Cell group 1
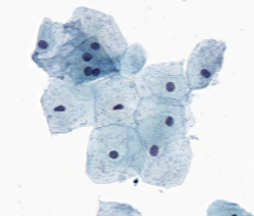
Papanicolaou-stained cervical cytology.
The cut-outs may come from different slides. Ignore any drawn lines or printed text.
{"finding": "intermediate squamous cell(s)", "category": "normal cellular component"}
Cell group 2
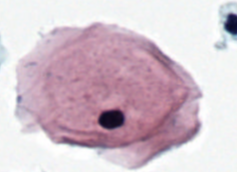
{"finding": "superficial squamous cell(s)", "category": "normal cellular component"}
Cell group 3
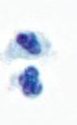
{"finding": "neutrophil(s)"}
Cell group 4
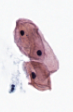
{"finding": "superficial squamous cell(s)", "category": "normal cellular component"}
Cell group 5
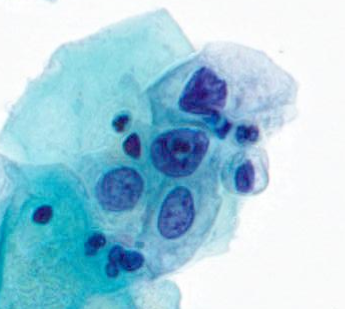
{"finding": "LSIL", "category": "epithelial cell abnormality, squamous"}
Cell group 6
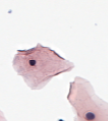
{"finding": "superficial squamous cell(s)", "category": "normal cellular component"}
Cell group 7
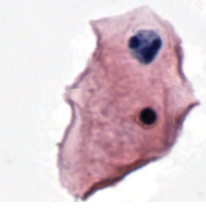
{"finding": "superficial squamous cell(s)", "category": "normal cellular component"}
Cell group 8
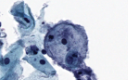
{"finding": "Gardnerella vaginalis", "category": "organism"}